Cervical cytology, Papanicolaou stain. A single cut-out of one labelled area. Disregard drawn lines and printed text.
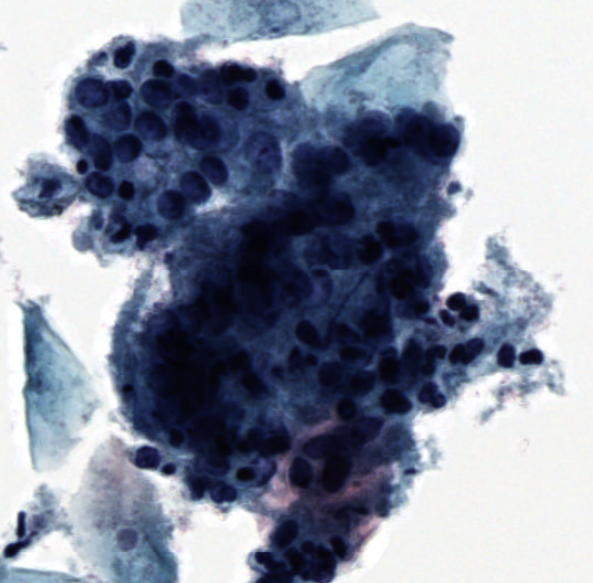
Squamous cell(s) with repair. Category: non-neoplastic finding.